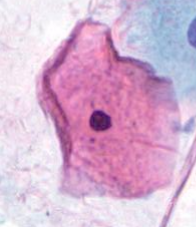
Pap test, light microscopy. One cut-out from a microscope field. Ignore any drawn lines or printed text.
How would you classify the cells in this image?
Interpretation: superficial squamous cell(s).